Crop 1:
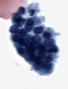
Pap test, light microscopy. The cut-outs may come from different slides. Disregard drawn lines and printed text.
Interpretation: endocervical glandular cell(s).
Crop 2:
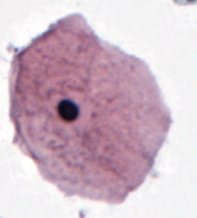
Seen here: superficial squamous cell(s) (category: normal cellular component).
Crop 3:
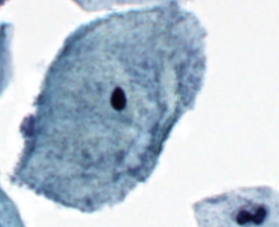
Seen here: superficial squamous cell(s) (category: normal cellular component).
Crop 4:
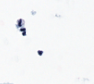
Interpretation: neutrophil(s).
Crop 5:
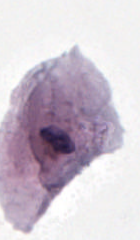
Superficial squamous cell(s). Category: normal cellular component.